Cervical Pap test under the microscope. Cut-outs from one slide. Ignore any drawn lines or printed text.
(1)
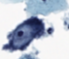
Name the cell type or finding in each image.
Seen here: Gardnerella vaginalis (shift in flora suggestive of bacterial vaginosis) (category: organism).
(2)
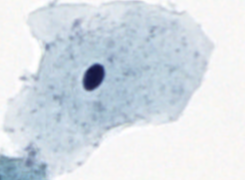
This shows intermediate squamous cell(s).
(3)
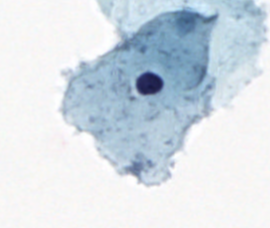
Read as intermediate squamous cell(s).
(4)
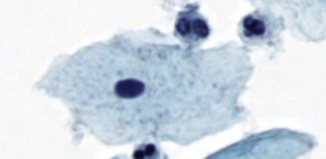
Intermediate squamous cell(s). Category: normal cellular component.
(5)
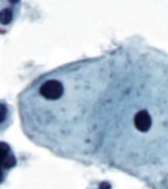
Seen here: intermediate squamous cell(s) (category: normal cellular component).